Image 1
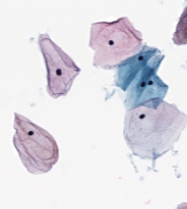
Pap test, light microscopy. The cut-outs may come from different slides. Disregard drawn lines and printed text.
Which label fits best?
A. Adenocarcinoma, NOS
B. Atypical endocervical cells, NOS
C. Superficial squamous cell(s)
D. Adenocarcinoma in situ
C. Superficial squamous cell(s)
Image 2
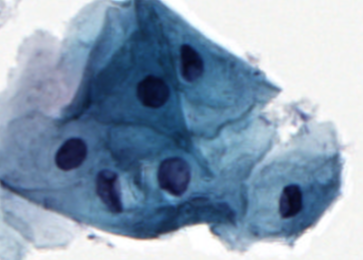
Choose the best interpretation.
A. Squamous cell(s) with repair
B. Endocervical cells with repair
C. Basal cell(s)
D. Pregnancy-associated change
A. Squamous cell(s) with repair
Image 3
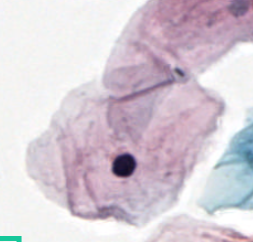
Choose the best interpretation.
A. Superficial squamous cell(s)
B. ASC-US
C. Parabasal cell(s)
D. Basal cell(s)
A. Superficial squamous cell(s)